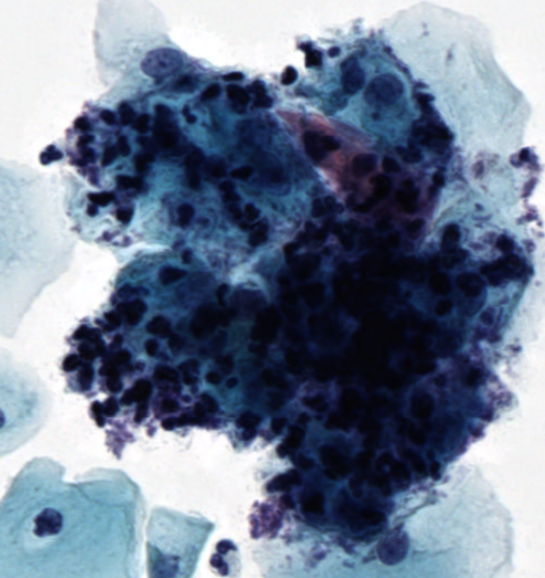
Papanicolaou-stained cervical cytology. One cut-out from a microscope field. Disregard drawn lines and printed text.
Candida spp. Category: organism.